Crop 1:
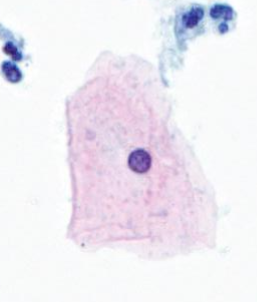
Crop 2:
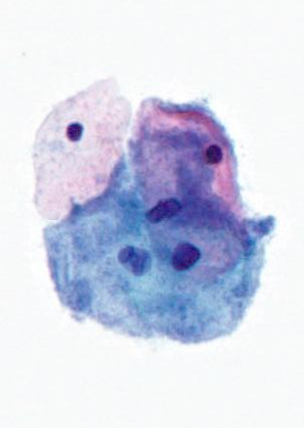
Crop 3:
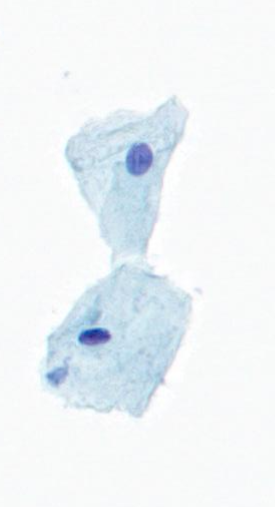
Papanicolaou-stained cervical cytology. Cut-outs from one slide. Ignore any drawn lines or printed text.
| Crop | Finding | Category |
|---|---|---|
| 1 | superficial squamous cell(s) | normal cellular component |
| 2 | shift in flora suggestive of bacterial vaginosis | organism |
| 3 | intermediate squamous cell(s) | normal cellular component |